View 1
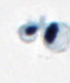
Cervical cytology, Papanicolaou stain.
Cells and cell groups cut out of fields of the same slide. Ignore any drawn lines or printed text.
Finding: polymorphonuclear neutrophil(s)
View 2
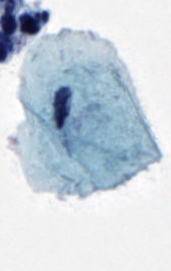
Finding: intermediate squamous cell(s)
Category: normal cellular component